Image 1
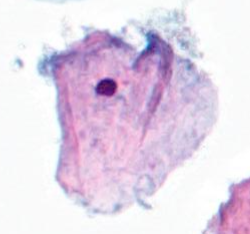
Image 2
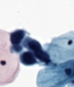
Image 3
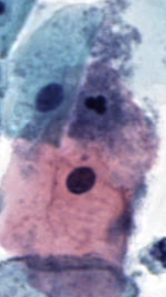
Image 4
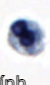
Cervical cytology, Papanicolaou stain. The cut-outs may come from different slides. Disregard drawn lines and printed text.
Image 1: superficial squamous cell(s)
Image 2: atypical glandular cells, favor neoplastic
Image 3: superficial squamous cell(s)
Image 4: neutrophil(s)